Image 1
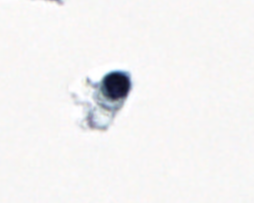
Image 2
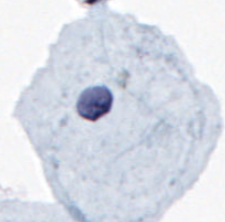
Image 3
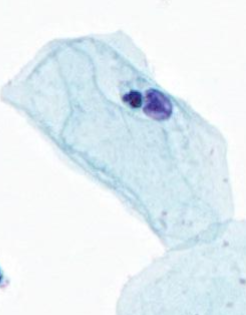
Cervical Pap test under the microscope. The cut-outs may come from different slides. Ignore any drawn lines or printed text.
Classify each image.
Image 1: lymphocyte(s)
Image 2: intermediate squamous cell(s)
Image 3: intermediate squamous cell(s)